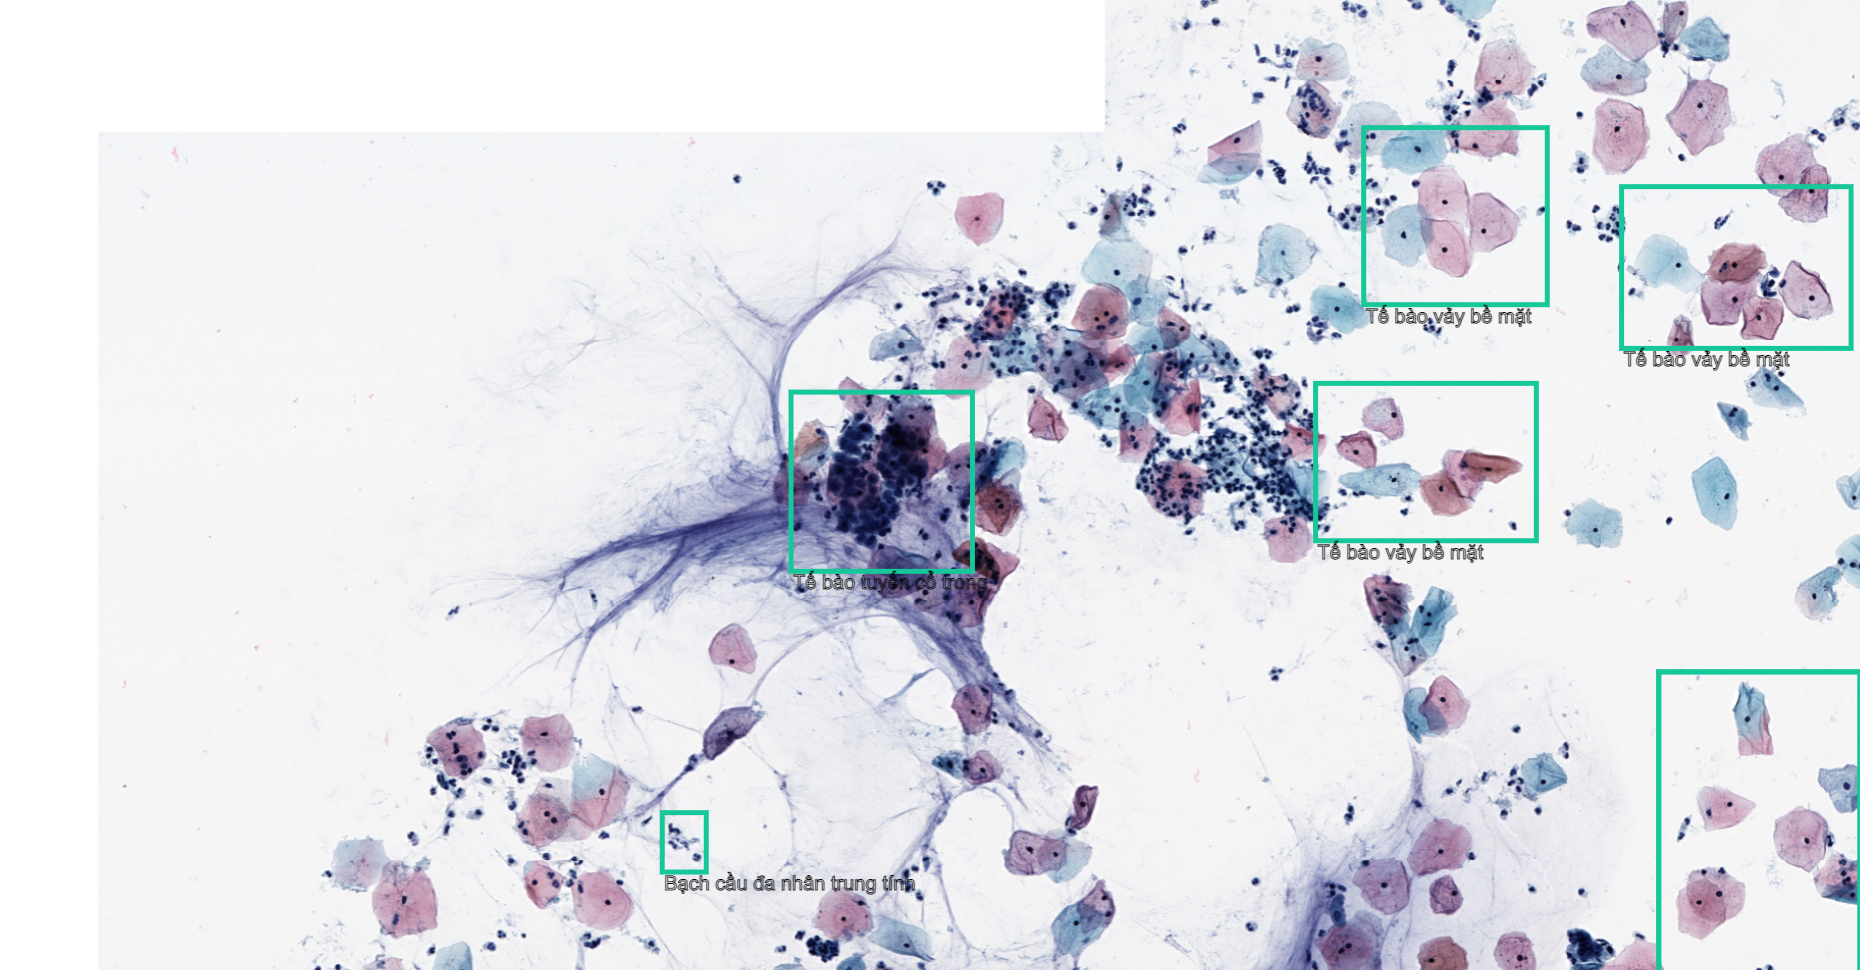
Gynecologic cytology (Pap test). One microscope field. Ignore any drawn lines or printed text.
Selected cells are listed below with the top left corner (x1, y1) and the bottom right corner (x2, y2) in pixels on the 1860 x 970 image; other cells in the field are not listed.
- x1=647, y1=615, x2=870, y2=777: superficial squamous cell(s)
- x1=662, y1=813, x2=706, y2=872: neutrophil(s)
- x1=791, y1=392, x2=972, y2=571: endocervical cell(s)
- x1=907, y1=158, x2=967, y2=211: neutrophil(s)
- x1=1124, y1=420, x2=1260, y2=538: neutrophil(s)
- x1=1157, y1=224, x2=1212, y2=270: neutrophil(s)
- x1=1278, y1=801, x2=1556, y2=970: superficial squamous cell(s)
- x1=1316, y1=383, x2=1536, y2=541: superficial squamous cell(s)
- x1=1364, y1=128, x2=1547, y2=305: superficial squamous cell(s)
- x1=1622, y1=187, x2=1851, y2=348: superficial squamous cell(s)
- x1=1659, y1=672, x2=1860, y2=970: superficial squamous cell(s)